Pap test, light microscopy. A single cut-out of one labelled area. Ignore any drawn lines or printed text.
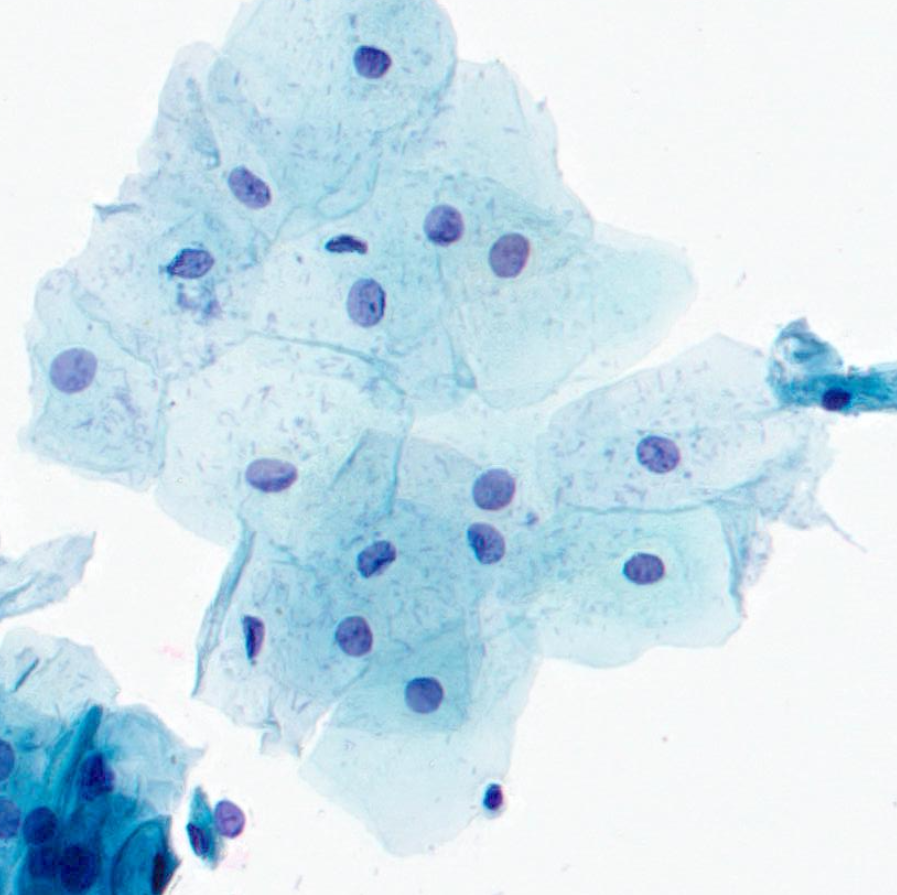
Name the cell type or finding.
The finding here is intermediate squamous cell(s).